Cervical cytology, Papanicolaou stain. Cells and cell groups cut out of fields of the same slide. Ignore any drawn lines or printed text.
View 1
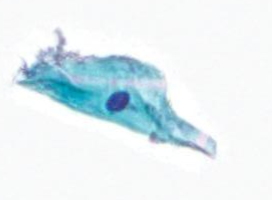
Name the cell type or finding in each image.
The finding here is intermediate squamous cell(s).
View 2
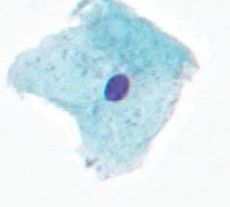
Interpretation: intermediate squamous cell(s).
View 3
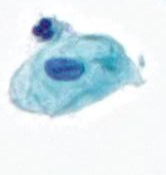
The finding here is intermediate squamous cell(s).
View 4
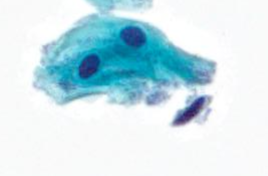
Intermediate squamous cell(s).
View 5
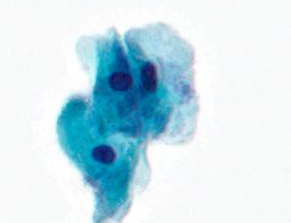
Interpretation: superficial squamous cell(s).
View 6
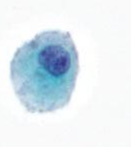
This shows squamous metaplasia.
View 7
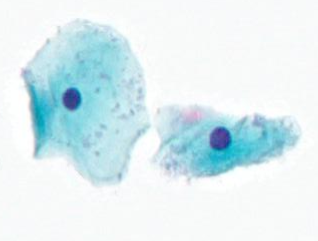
The finding here is intermediate squamous cell(s).
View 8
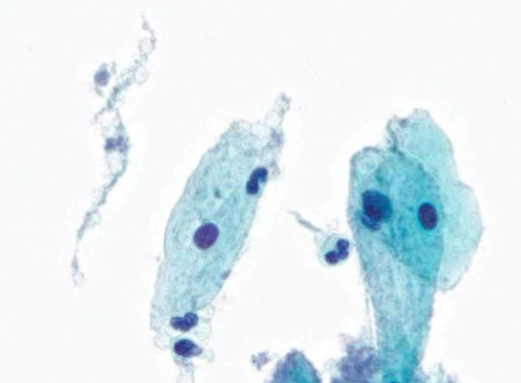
Intermediate squamous cell(s).